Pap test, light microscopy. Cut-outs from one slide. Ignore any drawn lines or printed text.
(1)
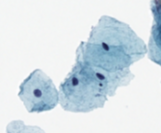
Finding: intermediate squamous cell(s)
Category: normal cellular component
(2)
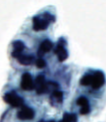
Finding: neutrophil(s)
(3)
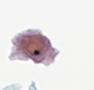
Finding: superficial squamous cell(s)
Category: normal cellular component
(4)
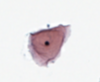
Finding: superficial squamous cell(s)
Category: normal cellular component
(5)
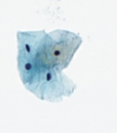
Finding: superficial squamous cell(s)
Category: normal cellular component
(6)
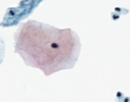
Finding: superficial squamous cell(s)
Category: normal cellular component
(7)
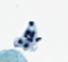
Finding: neutrophil(s)
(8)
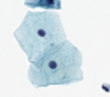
Finding: intermediate squamous cell(s)
Category: normal cellular component